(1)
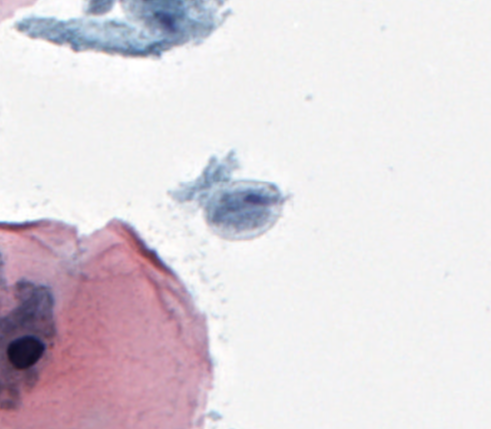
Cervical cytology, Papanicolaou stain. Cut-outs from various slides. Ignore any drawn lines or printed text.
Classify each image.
Seen here: Trichomonas vaginalis (category: organism).
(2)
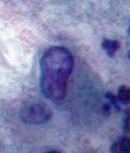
Squamous cell carcinoma (SCC).
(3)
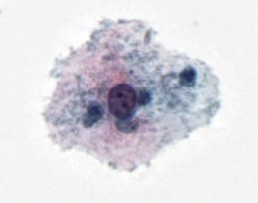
This shows intermediate squamous cell(s).